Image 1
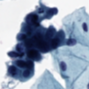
Pap test, light microscopy.
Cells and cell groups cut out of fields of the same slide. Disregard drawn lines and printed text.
Interpretation: squamous metaplasia.
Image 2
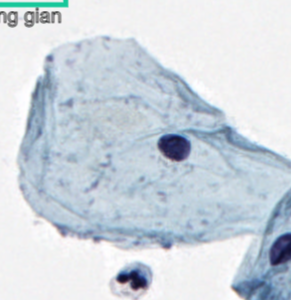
Read as intermediate squamous cell(s).
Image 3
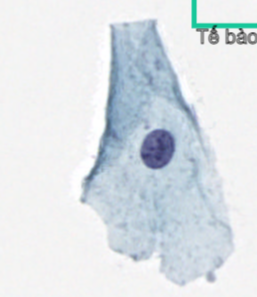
This shows intermediate squamous cell(s).
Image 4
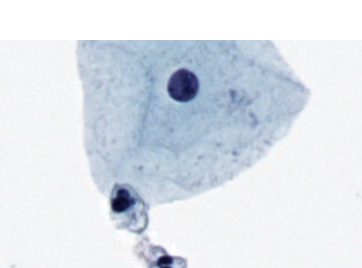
Intermediate squamous cell(s). Category: normal cellular component.
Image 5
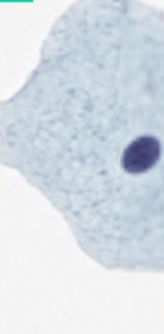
Intermediate squamous cell(s).